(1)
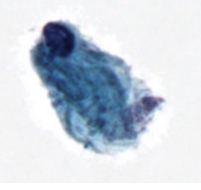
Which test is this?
Gynecologic cytology (Pap test).
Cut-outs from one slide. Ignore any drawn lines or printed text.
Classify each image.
Seen here: intermediate squamous cell(s) (category: normal cellular component).
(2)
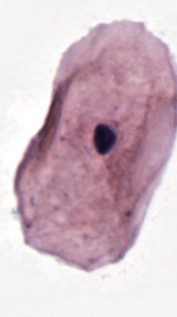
Interpretation: superficial squamous cell(s).
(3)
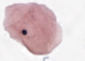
The finding here is superficial squamous cell(s).
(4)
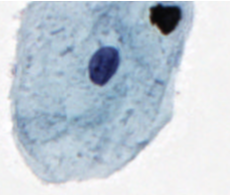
The finding here is intermediate squamous cell(s).
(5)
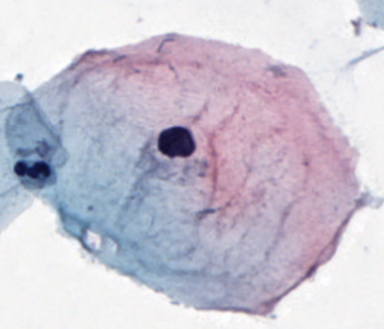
Superficial squamous cell(s). Category: normal cellular component.
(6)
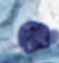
The finding here is basal cell(s).
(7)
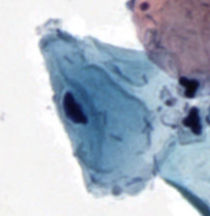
The finding here is intermediate squamous cell(s).
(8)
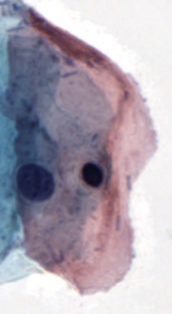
Superficial squamous cell(s).